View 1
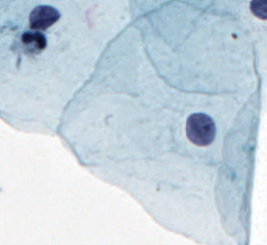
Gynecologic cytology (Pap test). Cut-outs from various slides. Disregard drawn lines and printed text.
Interpretation: intermediate squamous cell(s).
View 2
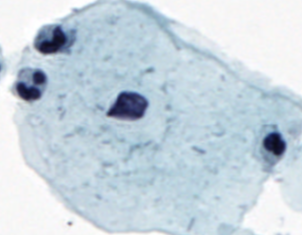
Superficial squamous cell(s).
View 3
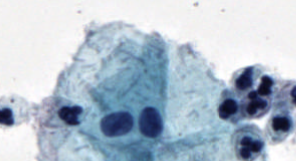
Seen here: intermediate squamous cell(s) (category: normal cellular component).
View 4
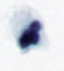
Neutrophil(s).